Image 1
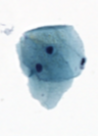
Pap test, light microscopy.
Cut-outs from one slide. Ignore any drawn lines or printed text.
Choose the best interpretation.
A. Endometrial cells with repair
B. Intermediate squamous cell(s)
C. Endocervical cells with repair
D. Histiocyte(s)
B. Intermediate squamous cell(s)
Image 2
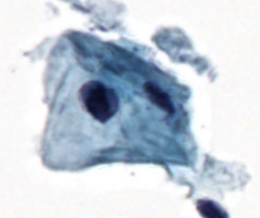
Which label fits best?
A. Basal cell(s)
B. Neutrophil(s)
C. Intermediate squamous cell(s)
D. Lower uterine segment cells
C. Intermediate squamous cell(s)